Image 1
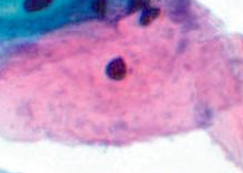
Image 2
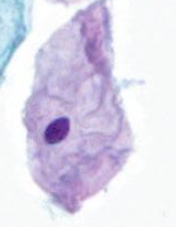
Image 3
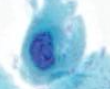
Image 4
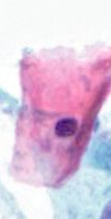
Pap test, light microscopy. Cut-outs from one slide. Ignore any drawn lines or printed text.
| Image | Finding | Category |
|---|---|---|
| 1 | superficial squamous cell(s) | normal cellular component |
| 2 | superficial squamous cell(s) | normal cellular component |
| 3 | squamous metaplasia | non-neoplastic finding |
| 4 | superficial squamous cell(s) | normal cellular component |